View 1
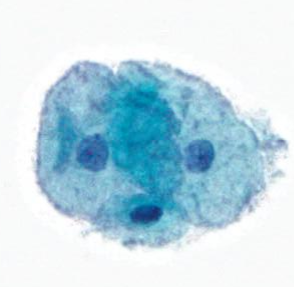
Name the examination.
Cervical cytology, Papanicolaou stain.
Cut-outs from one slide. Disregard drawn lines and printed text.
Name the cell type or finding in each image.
Seen here: Gardnerella vaginalis (category: organism).
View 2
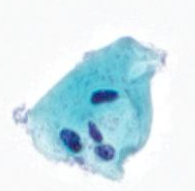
Read as intermediate squamous cell(s).
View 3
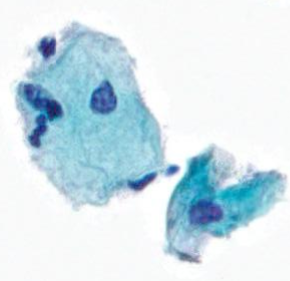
Read as intermediate squamous cell(s).
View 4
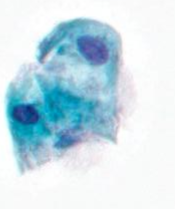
Gardnerella vaginalis. Category: organism.
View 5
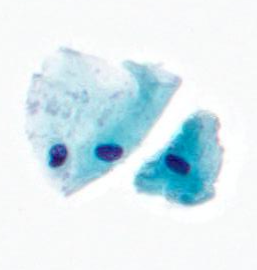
Interpretation: intermediate squamous cell(s).